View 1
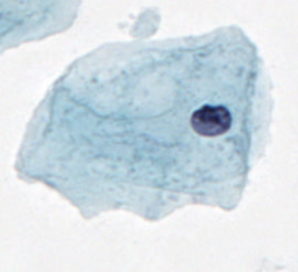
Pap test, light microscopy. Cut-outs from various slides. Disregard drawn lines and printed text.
The finding here is intermediate squamous cell(s).
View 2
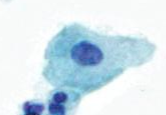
The finding here is squamous metaplasia.
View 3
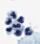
Interpretation: polymorphonuclear neutrophil(s).
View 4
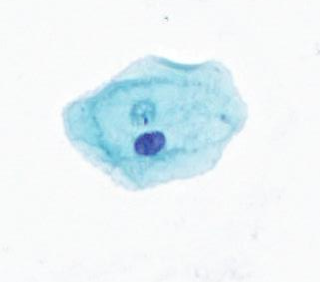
Interpretation: intermediate squamous cell(s).
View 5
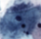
Seen here: Gardnerella vaginalis (shift in flora suggestive of bacterial vaginosis) (category: organism).
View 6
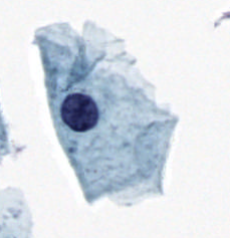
This shows intermediate squamous cell(s).
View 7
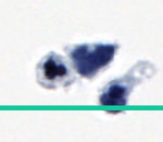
Polymorphonuclear neutrophil(s).
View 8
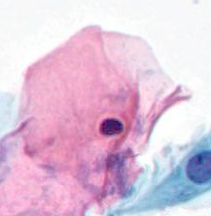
The finding here is superficial squamous cell(s).